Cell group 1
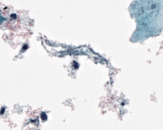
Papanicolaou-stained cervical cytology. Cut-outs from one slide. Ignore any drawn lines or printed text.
{"finding": "Candida spp.", "category": "organism"}
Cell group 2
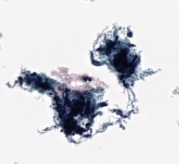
{"finding": "Candida spp.", "category": "organism"}
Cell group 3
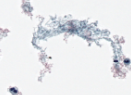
{"finding": "Candida spp.", "category": "organism"}
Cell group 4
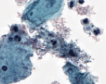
{"finding": "Candida spp.", "category": "organism"}
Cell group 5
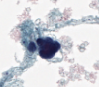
{"finding": "atypical glandular cells, NOS", "category": "epithelial cell abnormality, glandular"}